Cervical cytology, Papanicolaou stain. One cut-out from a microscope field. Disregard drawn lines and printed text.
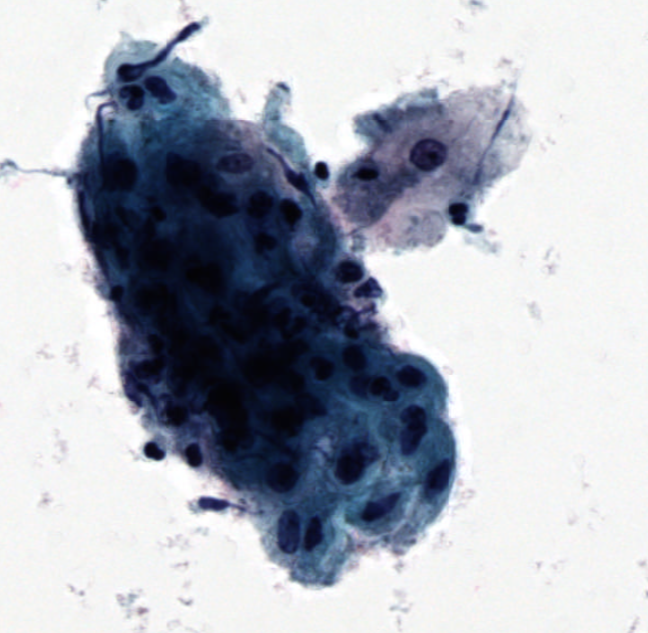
Finding: ASC-US
Category: epithelial cell abnormality, squamous